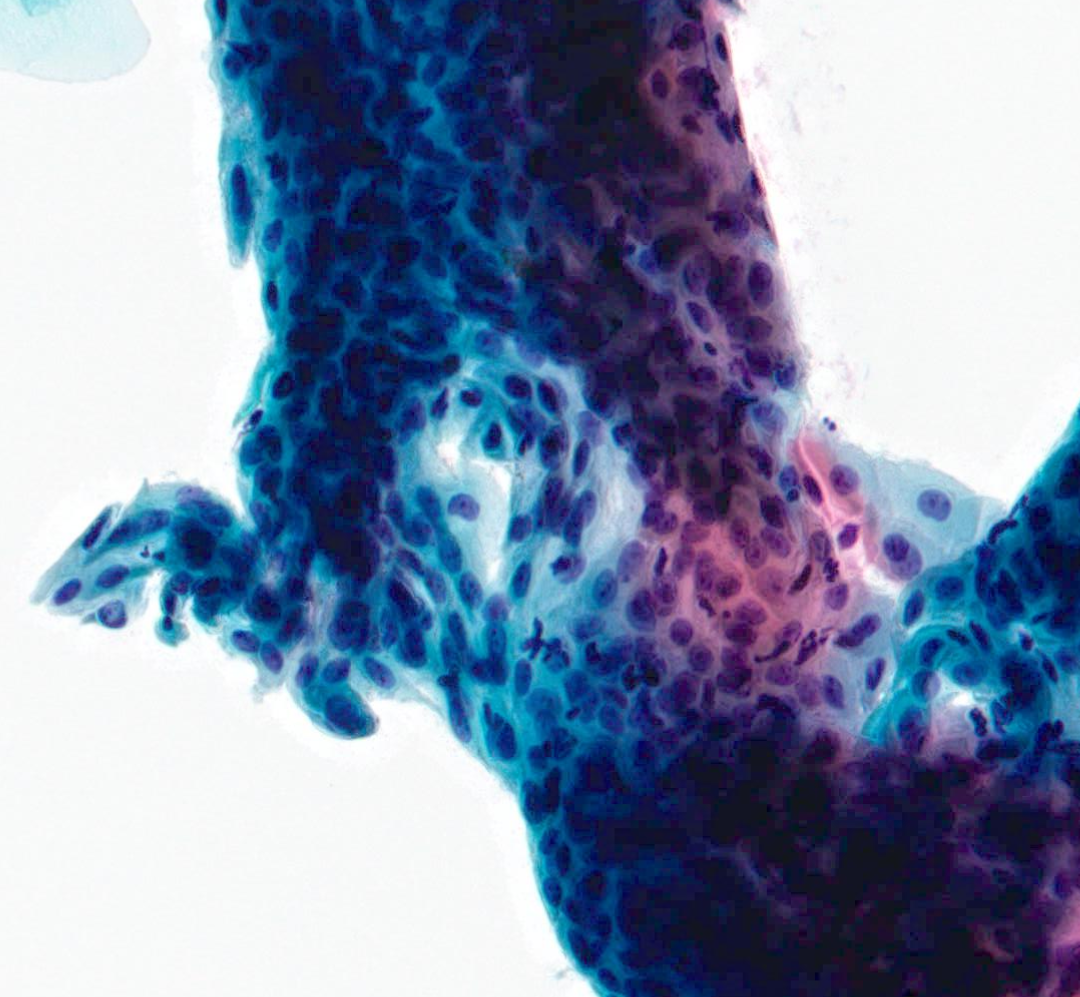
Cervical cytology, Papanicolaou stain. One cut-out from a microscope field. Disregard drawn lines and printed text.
{"finding": "squamous metaplasia", "category": "non-neoplastic finding"}